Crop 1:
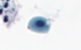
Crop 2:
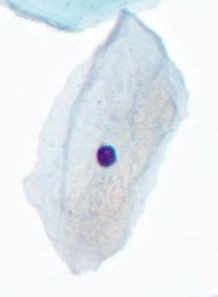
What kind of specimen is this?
Papanicolaou-stained cervical cytology.
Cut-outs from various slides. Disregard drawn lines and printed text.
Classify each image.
Crop 1: parabasal cell(s)
Crop 2: superficial squamous cell(s)